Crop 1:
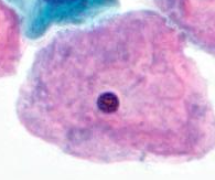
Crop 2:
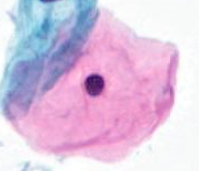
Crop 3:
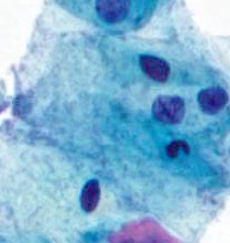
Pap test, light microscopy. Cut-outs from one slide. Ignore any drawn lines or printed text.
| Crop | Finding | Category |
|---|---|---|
| 1 | Gardnerella vaginalis | organism |
| 2 | superficial squamous cell(s) | normal cellular component |
| 3 | Gardnerella vaginalis | organism |